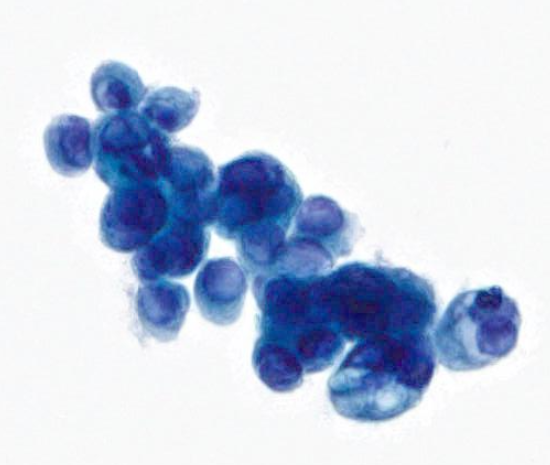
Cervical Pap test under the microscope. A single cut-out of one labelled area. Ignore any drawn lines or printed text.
Seen here: cellular changes consistent with herpes simplex virus (category: organism).